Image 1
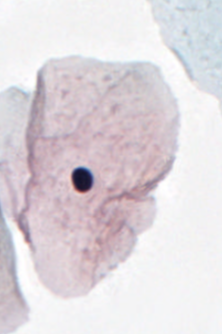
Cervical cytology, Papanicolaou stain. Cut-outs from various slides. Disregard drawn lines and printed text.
{"finding": "superficial squamous cell(s)", "category": "normal cellular component"}
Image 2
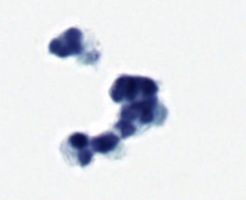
{"finding": "neutrophil(s)"}
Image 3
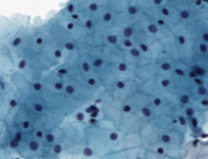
{"finding": "intermediate squamous cell(s)", "category": "normal cellular component"}
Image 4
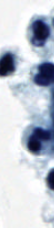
{"finding": "neutrophil(s)"}